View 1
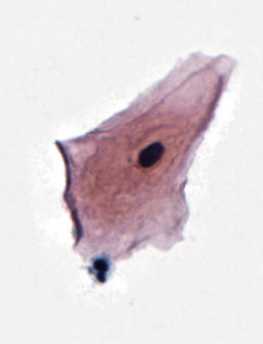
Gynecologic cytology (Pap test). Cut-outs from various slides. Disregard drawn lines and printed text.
Read as superficial squamous cell(s).
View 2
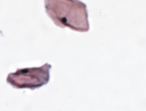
Seen here: superficial squamous cell(s) (category: normal cellular component).
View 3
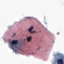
This shows superficial squamous cell(s).
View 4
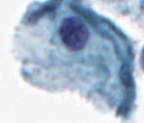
The finding here is intermediate squamous cell(s).
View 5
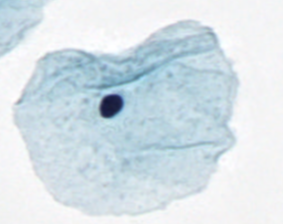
This shows superficial squamous cell(s).
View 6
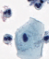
Seen here: intermediate squamous cell(s) (category: normal cellular component).
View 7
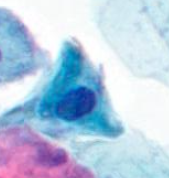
Seen here: ASC-US (category: epithelial cell abnormality, squamous).
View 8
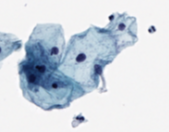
Intermediate squamous cell(s). Category: normal cellular component.